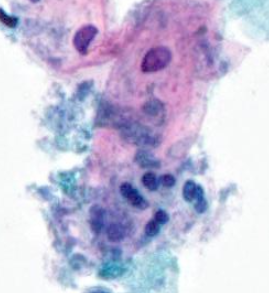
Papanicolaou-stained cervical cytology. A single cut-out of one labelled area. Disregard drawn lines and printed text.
Finding: shift in flora suggestive of bacterial vaginosis
Category: organism